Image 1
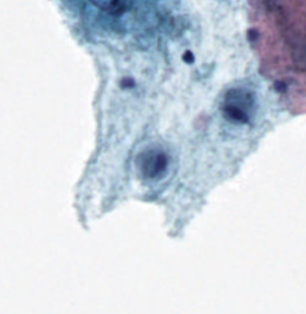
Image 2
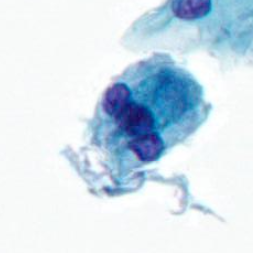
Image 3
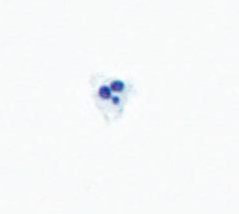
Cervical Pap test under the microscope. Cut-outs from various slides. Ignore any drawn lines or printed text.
Image 1: Trichomonas vaginalis
Image 2: endocervical cell(s)
Image 3: polymorphonuclear neutrophil(s)